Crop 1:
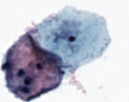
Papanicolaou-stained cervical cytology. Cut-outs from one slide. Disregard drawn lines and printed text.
Read as Gardnerella vaginalis (shift in flora suggestive of bacterial vaginosis).
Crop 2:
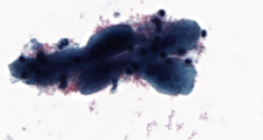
Read as cell(s) infected with herpes simplex virus (HSV).
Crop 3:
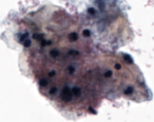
Read as Gardnerella vaginalis (shift in flora suggestive of bacterial vaginosis).
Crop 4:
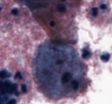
This shows Gardnerella vaginalis (shift in flora suggestive of bacterial vaginosis).